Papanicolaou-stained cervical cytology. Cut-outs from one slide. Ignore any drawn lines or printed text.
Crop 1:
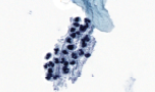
The finding here is polymorphonuclear neutrophil(s).
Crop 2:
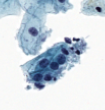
The finding here is polymorphonuclear neutrophil(s).
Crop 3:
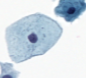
Seen here: intermediate squamous cell(s) (category: normal cellular component).
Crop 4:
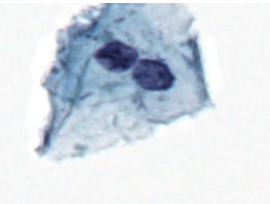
Intermediate squamous cell(s).
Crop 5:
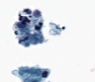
Interpretation: polymorphonuclear neutrophil(s).